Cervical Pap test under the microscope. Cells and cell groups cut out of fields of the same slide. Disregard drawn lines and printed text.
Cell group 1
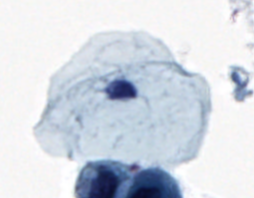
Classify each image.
Intermediate squamous cell(s).
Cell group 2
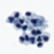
Read as polymorphonuclear neutrophil(s).